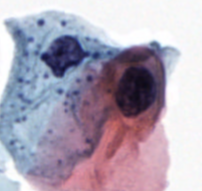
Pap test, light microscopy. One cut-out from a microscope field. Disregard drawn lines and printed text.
The finding here is atypical squamous cells of undetermined significance (ASC-US).